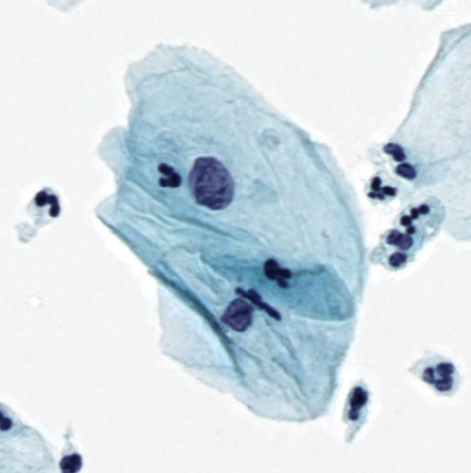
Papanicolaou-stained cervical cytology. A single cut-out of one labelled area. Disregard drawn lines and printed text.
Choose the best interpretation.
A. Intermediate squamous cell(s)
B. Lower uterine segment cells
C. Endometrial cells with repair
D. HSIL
A. Intermediate squamous cell(s)